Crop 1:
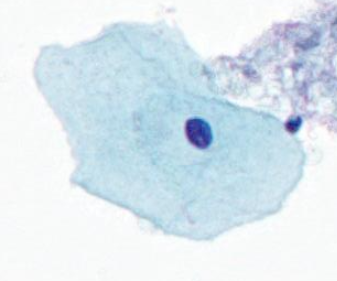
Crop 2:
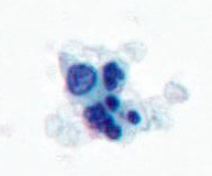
Cervical Pap test under the microscope.
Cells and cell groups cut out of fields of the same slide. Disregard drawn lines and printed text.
Crop 1: intermediate squamous cell(s)
Crop 2: neutrophil(s)